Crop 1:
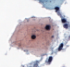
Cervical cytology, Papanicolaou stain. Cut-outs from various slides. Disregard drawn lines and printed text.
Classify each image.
Superficial squamous cell(s).
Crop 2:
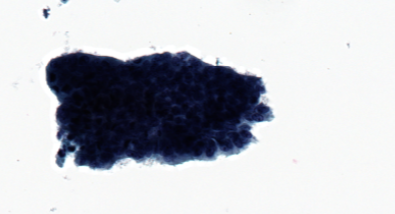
Interpretation: atypical glandular cells, favor neoplastic.